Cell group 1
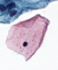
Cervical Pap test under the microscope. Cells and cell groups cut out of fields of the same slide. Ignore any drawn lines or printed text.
Read as superficial squamous cell(s).
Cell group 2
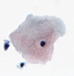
Interpretation: superficial squamous cell(s).
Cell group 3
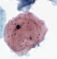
The finding here is superficial squamous cell(s).
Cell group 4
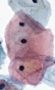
Read as superficial squamous cell(s).